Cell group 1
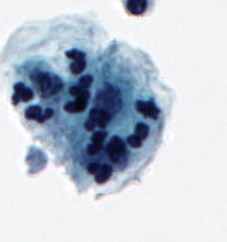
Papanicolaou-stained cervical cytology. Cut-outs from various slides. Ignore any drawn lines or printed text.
{"finding": "neutrophil(s)"}
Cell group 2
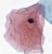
{"finding": "superficial squamous cell(s)", "category": "normal cellular component"}